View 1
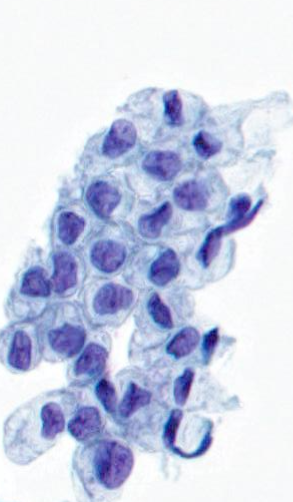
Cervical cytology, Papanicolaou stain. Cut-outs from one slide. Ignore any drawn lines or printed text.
This shows endocervical glandular cell(s).
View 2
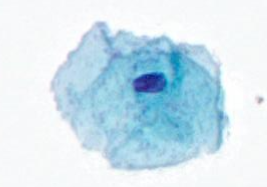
Intermediate squamous cell(s).
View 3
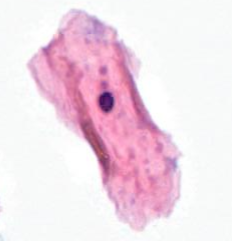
Superficial squamous cell(s). Category: normal cellular component.
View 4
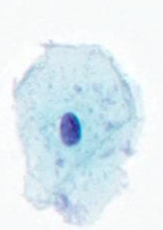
Seen here: intermediate squamous cell(s) (category: normal cellular component).
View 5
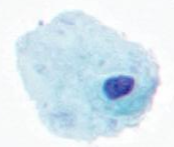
Interpretation: intermediate squamous cell(s).